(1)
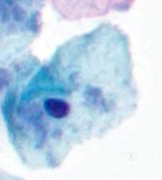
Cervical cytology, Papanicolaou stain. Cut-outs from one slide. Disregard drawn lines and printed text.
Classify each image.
Read as Gardnerella vaginalis (shift in flora suggestive of bacterial vaginosis).
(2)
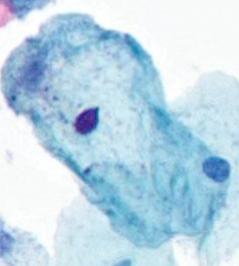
This shows intermediate squamous cell(s).
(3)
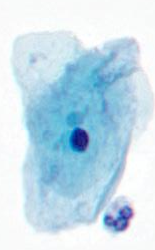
Interpretation: intermediate squamous cell(s).
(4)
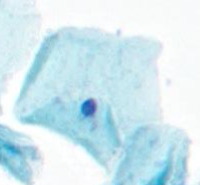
Intermediate squamous cell(s).